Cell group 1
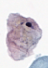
Pap test, light microscopy.
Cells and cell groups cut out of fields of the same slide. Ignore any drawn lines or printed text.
Superficial squamous cell(s).
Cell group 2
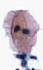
This shows superficial squamous cell(s).
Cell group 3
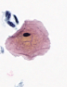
Superficial squamous cell(s).
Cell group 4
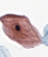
Read as superficial squamous cell(s).
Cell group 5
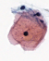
Read as superficial squamous cell(s).